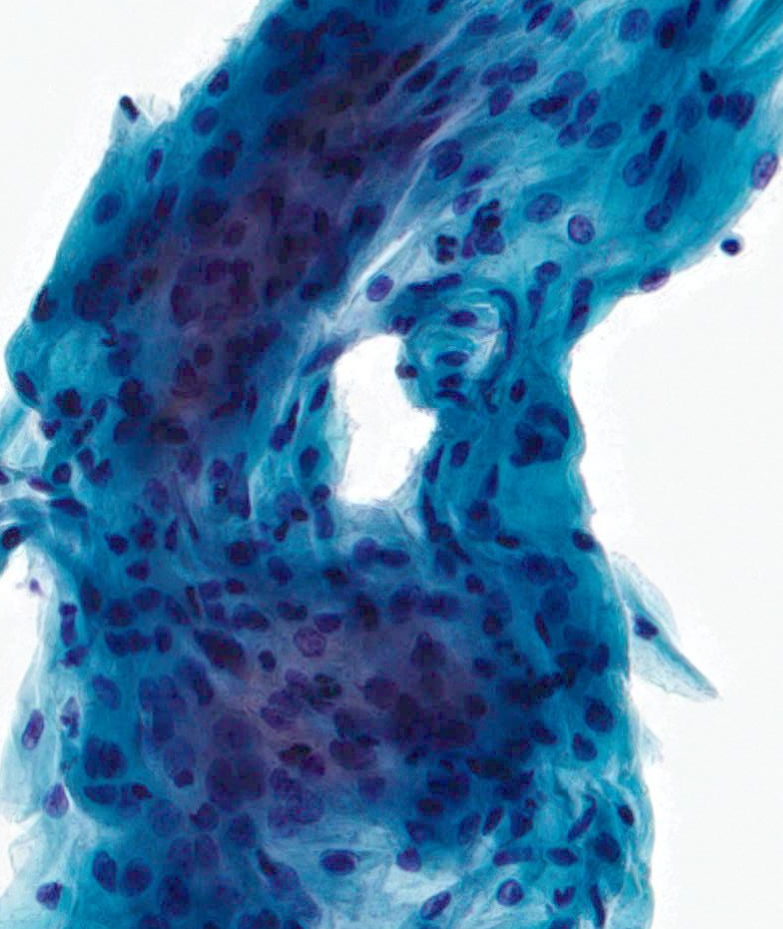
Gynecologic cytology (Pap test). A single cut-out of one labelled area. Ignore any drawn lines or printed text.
This shows intermediate squamous cell(s).